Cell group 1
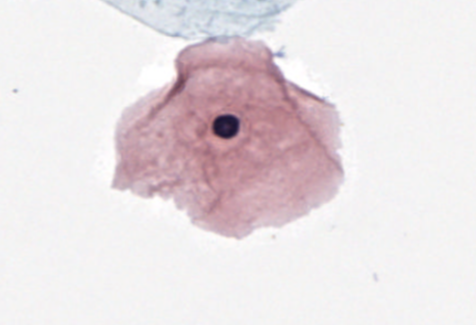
Pap test, light microscopy.
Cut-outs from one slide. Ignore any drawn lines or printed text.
Finding: superficial squamous cell(s)
Category: normal cellular component
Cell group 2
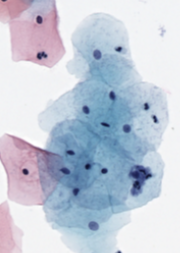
Finding: intermediate squamous cell(s)
Category: normal cellular component